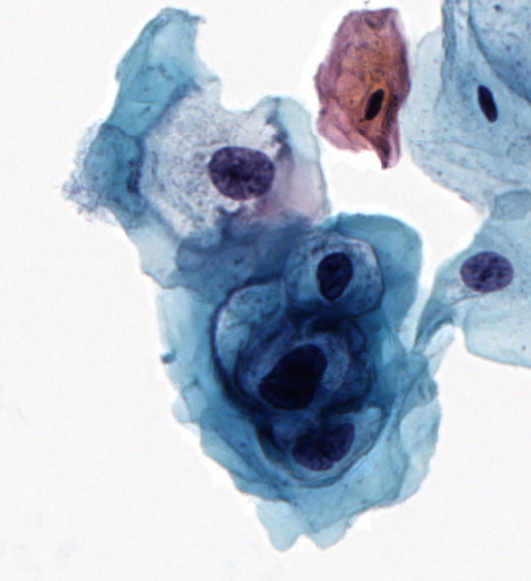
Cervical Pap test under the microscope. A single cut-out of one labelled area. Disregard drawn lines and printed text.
Seen here: low-grade squamous intraepithelial lesion (LSIL) (category: epithelial cell abnormality, squamous).